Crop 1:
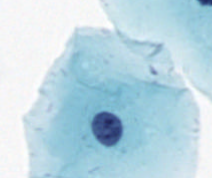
Papanicolaou-stained cervical cytology.
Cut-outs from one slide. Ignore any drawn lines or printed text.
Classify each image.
Seen here: intermediate squamous cell(s) (category: normal cellular component).
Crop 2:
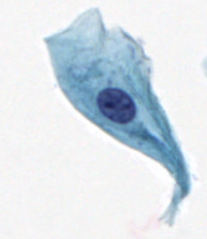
Interpretation: intermediate squamous cell(s).
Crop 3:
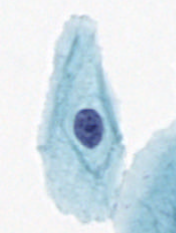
Intermediate squamous cell(s).
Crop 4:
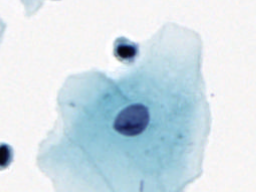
Seen here: intermediate squamous cell(s) (category: normal cellular component).
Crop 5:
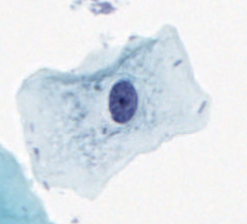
This shows intermediate squamous cell(s).
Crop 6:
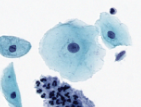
This shows intermediate squamous cell(s).